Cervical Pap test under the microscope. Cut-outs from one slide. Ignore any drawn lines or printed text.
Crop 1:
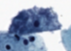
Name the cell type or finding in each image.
Interpretation: Gardnerella vaginalis (shift in flora suggestive of bacterial vaginosis).
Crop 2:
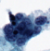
This shows endometrial cells.
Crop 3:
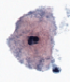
Gardnerella vaginalis (shift in flora suggestive of bacterial vaginosis). Category: organism.
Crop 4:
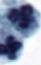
Read as neutrophil(s).
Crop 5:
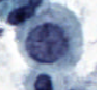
The finding here is atypical squamous cells, cannot exclude HSIL (ASC-H).